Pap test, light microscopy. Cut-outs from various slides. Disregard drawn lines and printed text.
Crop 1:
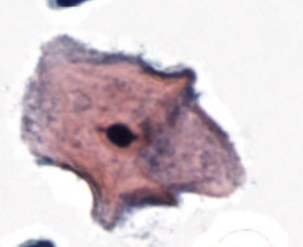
Shift in flora suggestive of bacterial vaginosis. Category: organism.
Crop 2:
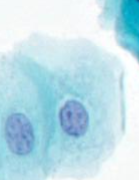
Read as intermediate squamous cell(s).
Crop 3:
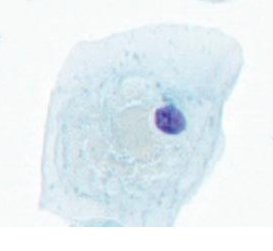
Seen here: intermediate squamous cell(s) (category: normal cellular component).
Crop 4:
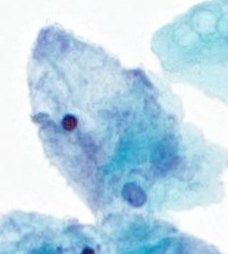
Seen here: shift in flora suggestive of bacterial vaginosis (category: organism).
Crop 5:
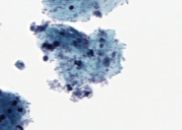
Read as shift in flora suggestive of bacterial vaginosis.
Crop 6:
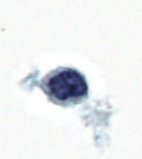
Read as histiocyte(s).